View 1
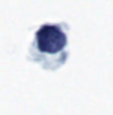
Cervical Pap test under the microscope.
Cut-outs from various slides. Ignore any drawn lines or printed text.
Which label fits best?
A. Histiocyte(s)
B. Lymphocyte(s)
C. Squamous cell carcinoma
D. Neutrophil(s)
B. Lymphocyte(s)
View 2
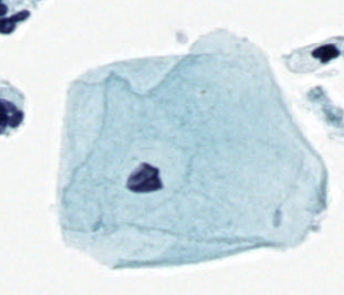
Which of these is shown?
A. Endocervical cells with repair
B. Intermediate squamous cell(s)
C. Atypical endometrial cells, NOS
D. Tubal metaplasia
B. Intermediate squamous cell(s)